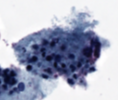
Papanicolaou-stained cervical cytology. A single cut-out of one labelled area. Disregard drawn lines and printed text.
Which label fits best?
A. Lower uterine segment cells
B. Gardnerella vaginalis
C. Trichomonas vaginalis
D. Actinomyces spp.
B. Gardnerella vaginalis